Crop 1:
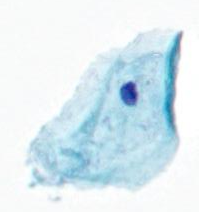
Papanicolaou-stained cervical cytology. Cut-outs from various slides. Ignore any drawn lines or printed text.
Intermediate squamous cell(s).
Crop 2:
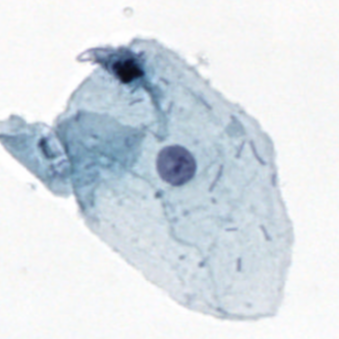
This shows intermediate squamous cell(s).
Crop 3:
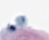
This shows Trichomonas vaginalis.
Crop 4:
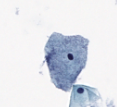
Interpretation: Gardnerella vaginalis.
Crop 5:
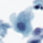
Seen here: squamous metaplasia (category: non-neoplastic finding).